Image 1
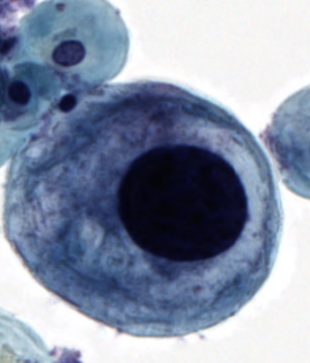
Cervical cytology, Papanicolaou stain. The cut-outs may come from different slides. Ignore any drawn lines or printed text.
Finding: HSIL
Category: epithelial cell abnormality, squamous
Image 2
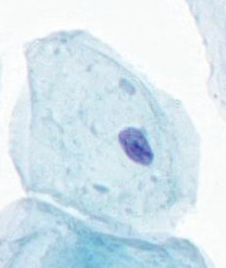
Finding: intermediate squamous cell(s)
Category: normal cellular component